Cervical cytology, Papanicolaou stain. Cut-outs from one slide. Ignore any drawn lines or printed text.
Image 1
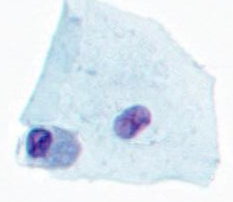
The finding here is intermediate squamous cell(s).
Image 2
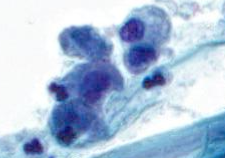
This shows ASC-US.
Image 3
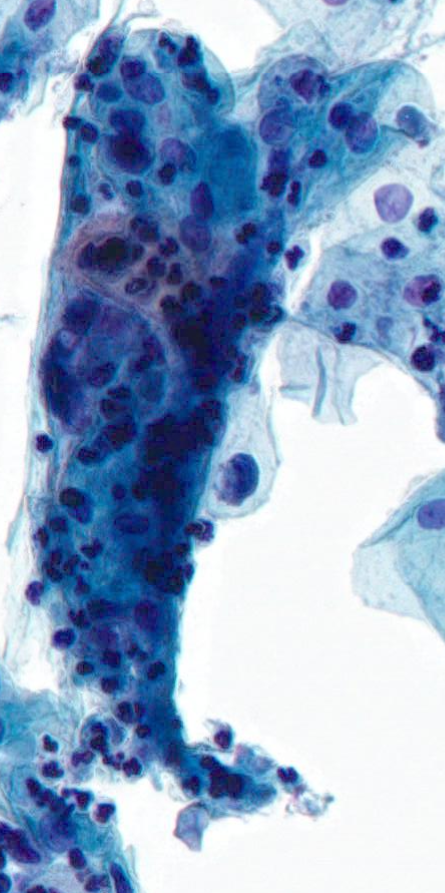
The finding here is ASC-US.
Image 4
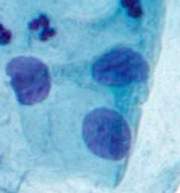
This shows ASC-US.
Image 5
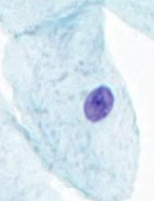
Intermediate squamous cell(s).